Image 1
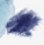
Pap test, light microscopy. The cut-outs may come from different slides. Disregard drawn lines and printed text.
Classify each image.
The finding here is Actinomyces spp.
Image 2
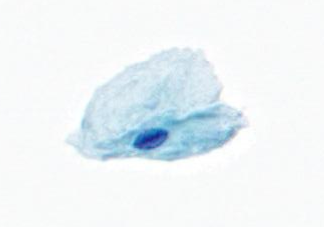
Read as intermediate squamous cell(s).
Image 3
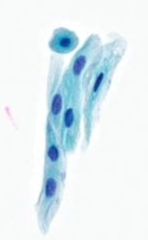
This shows parabasal cell(s).
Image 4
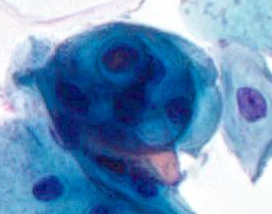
Read as low-grade squamous intraepithelial lesion (LSIL).
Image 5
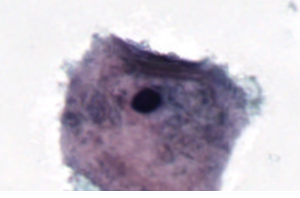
Interpretation: superficial squamous cell(s).
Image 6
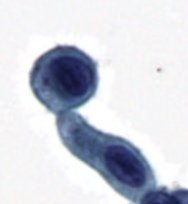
Read as squamous metaplasia.